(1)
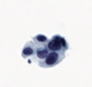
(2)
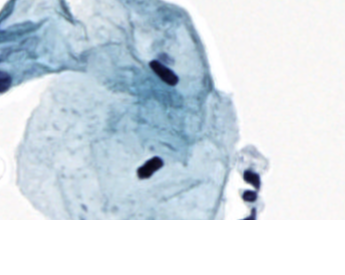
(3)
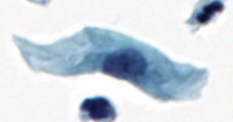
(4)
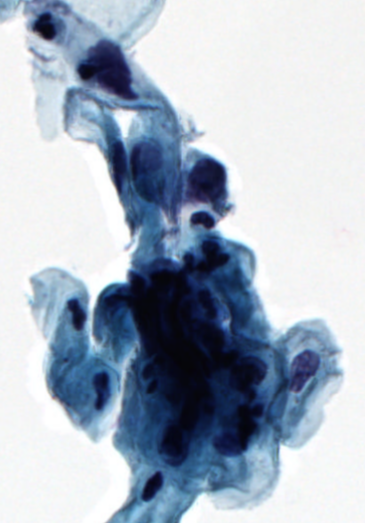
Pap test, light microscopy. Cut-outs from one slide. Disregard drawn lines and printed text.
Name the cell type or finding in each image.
Image 1: atypical squamous cells, cannot exclude HSIL (ASC-H)
Image 2: superficial squamous cell(s)
Image 3: intermediate squamous cell(s)
Image 4: low-grade squamous intraepithelial lesion (LSIL)